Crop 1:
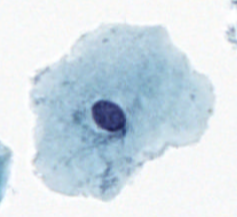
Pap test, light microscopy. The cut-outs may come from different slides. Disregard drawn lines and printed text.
Finding: intermediate squamous cell(s)
Category: normal cellular component
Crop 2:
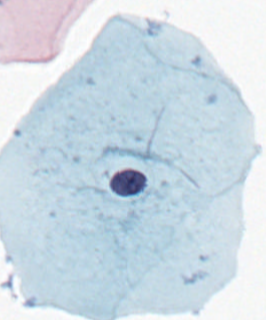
Finding: intermediate squamous cell(s)
Category: normal cellular component
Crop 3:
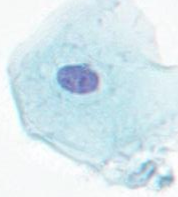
Finding: intermediate squamous cell(s)
Category: normal cellular component
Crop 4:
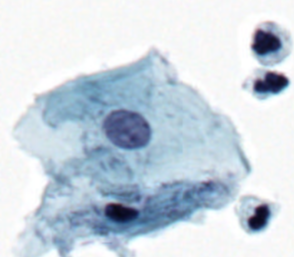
Finding: intermediate squamous cell(s)
Category: normal cellular component
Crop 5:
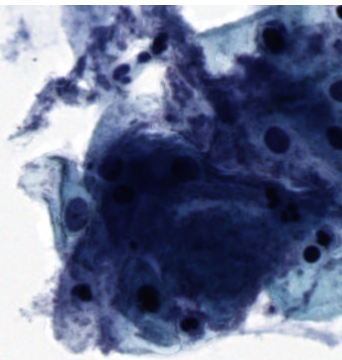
Finding: intermediate squamous cell(s)
Category: normal cellular component
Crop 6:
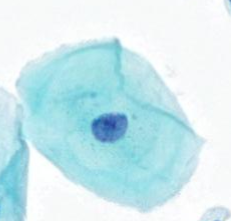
Finding: intermediate squamous cell(s)
Category: normal cellular component